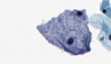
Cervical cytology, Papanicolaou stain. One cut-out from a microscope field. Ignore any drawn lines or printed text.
This shows shift in flora suggestive of bacterial vaginosis.